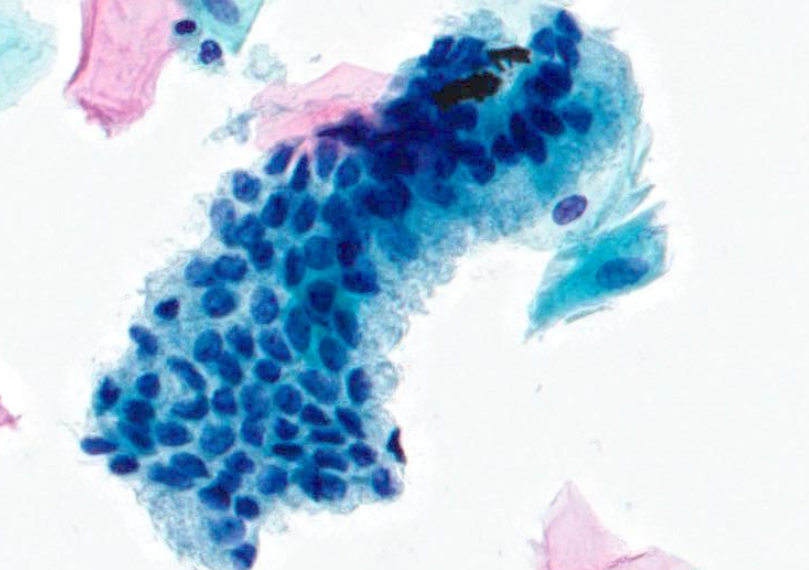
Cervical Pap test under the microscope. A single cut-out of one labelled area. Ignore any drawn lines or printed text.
Seen here: endocervical glandular cell(s) (category: normal cellular component).